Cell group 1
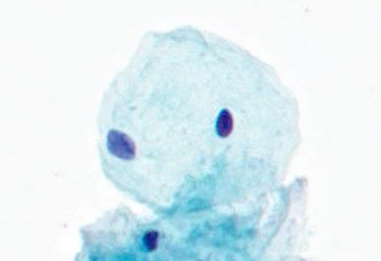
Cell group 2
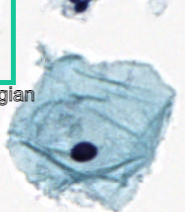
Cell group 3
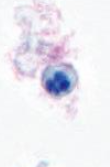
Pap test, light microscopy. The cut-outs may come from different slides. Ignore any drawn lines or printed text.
Cell group 1: superficial squamous cell(s)
Cell group 2: intermediate squamous cell(s)
Cell group 3: neutrophil(s)